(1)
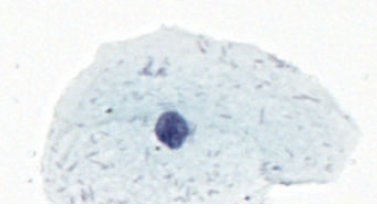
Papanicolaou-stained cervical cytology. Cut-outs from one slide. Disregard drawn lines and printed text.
{"finding": "intermediate squamous cell(s)", "category": "normal cellular component"}
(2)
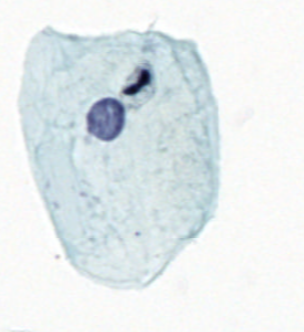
{"finding": "intermediate squamous cell(s)", "category": "normal cellular component"}
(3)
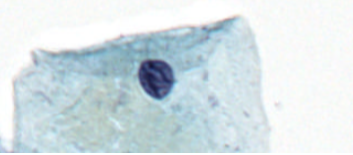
{"finding": "intermediate squamous cell(s)", "category": "normal cellular component"}
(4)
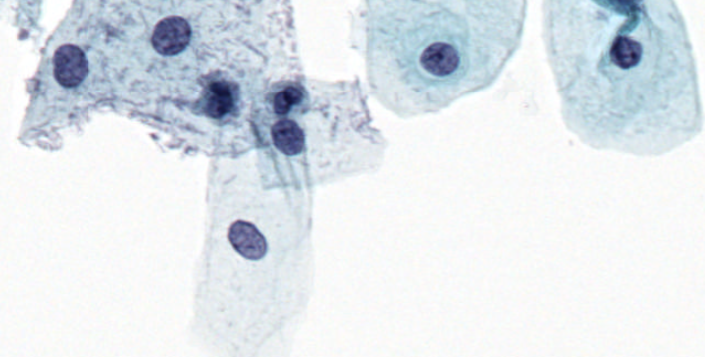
{"finding": "intermediate squamous cell(s)", "category": "normal cellular component"}
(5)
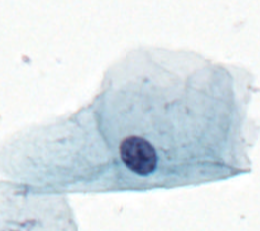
{"finding": "intermediate squamous cell(s)", "category": "normal cellular component"}
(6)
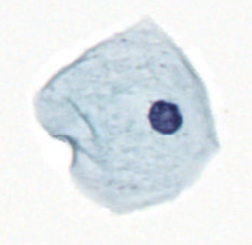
{"finding": "intermediate squamous cell(s)", "category": "normal cellular component"}